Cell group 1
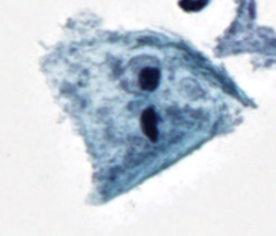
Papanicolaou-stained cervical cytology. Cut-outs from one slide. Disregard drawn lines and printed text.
This shows superficial squamous cell(s).
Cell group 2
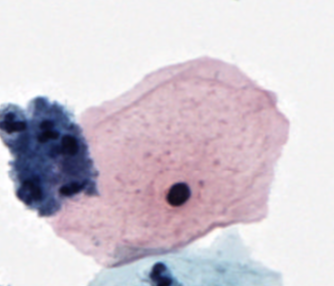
Superficial squamous cell(s).
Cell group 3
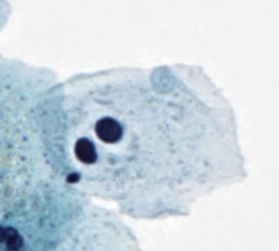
Superficial squamous cell(s).
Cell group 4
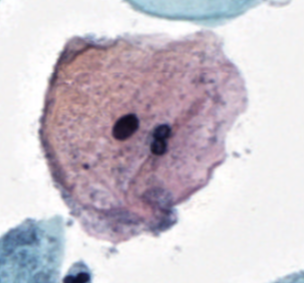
The finding here is superficial squamous cell(s).
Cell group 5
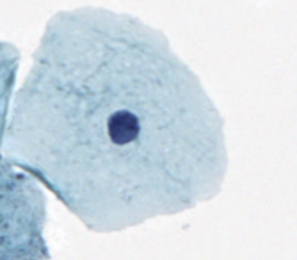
Seen here: intermediate squamous cell(s) (category: normal cellular component).
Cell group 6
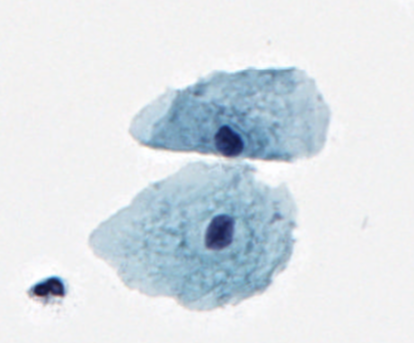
Seen here: intermediate squamous cell(s) (category: normal cellular component).
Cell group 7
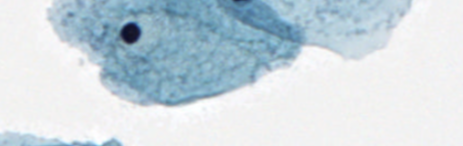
The finding here is superficial squamous cell(s).